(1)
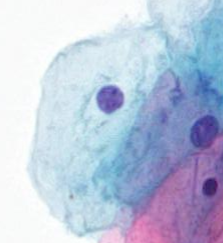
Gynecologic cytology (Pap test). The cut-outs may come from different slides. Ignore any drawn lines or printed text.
Intermediate squamous cell(s). Category: normal cellular component.
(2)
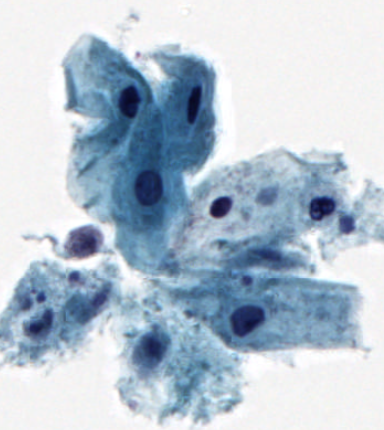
Gardnerella vaginalis (shift in flora suggestive of bacterial vaginosis). Category: organism.
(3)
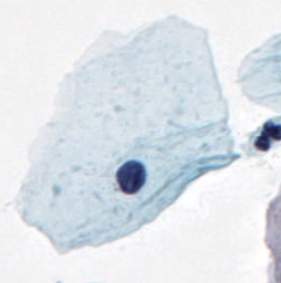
The finding here is intermediate squamous cell(s).
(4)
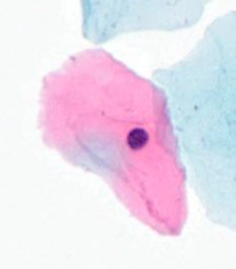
Superficial squamous cell(s). Category: normal cellular component.